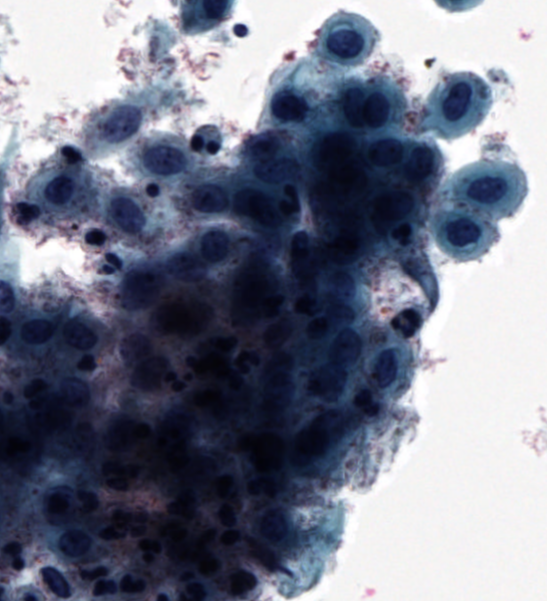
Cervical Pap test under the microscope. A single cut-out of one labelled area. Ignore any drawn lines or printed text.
{"finding": "parabasal cell(s)", "category": "normal cellular component"}